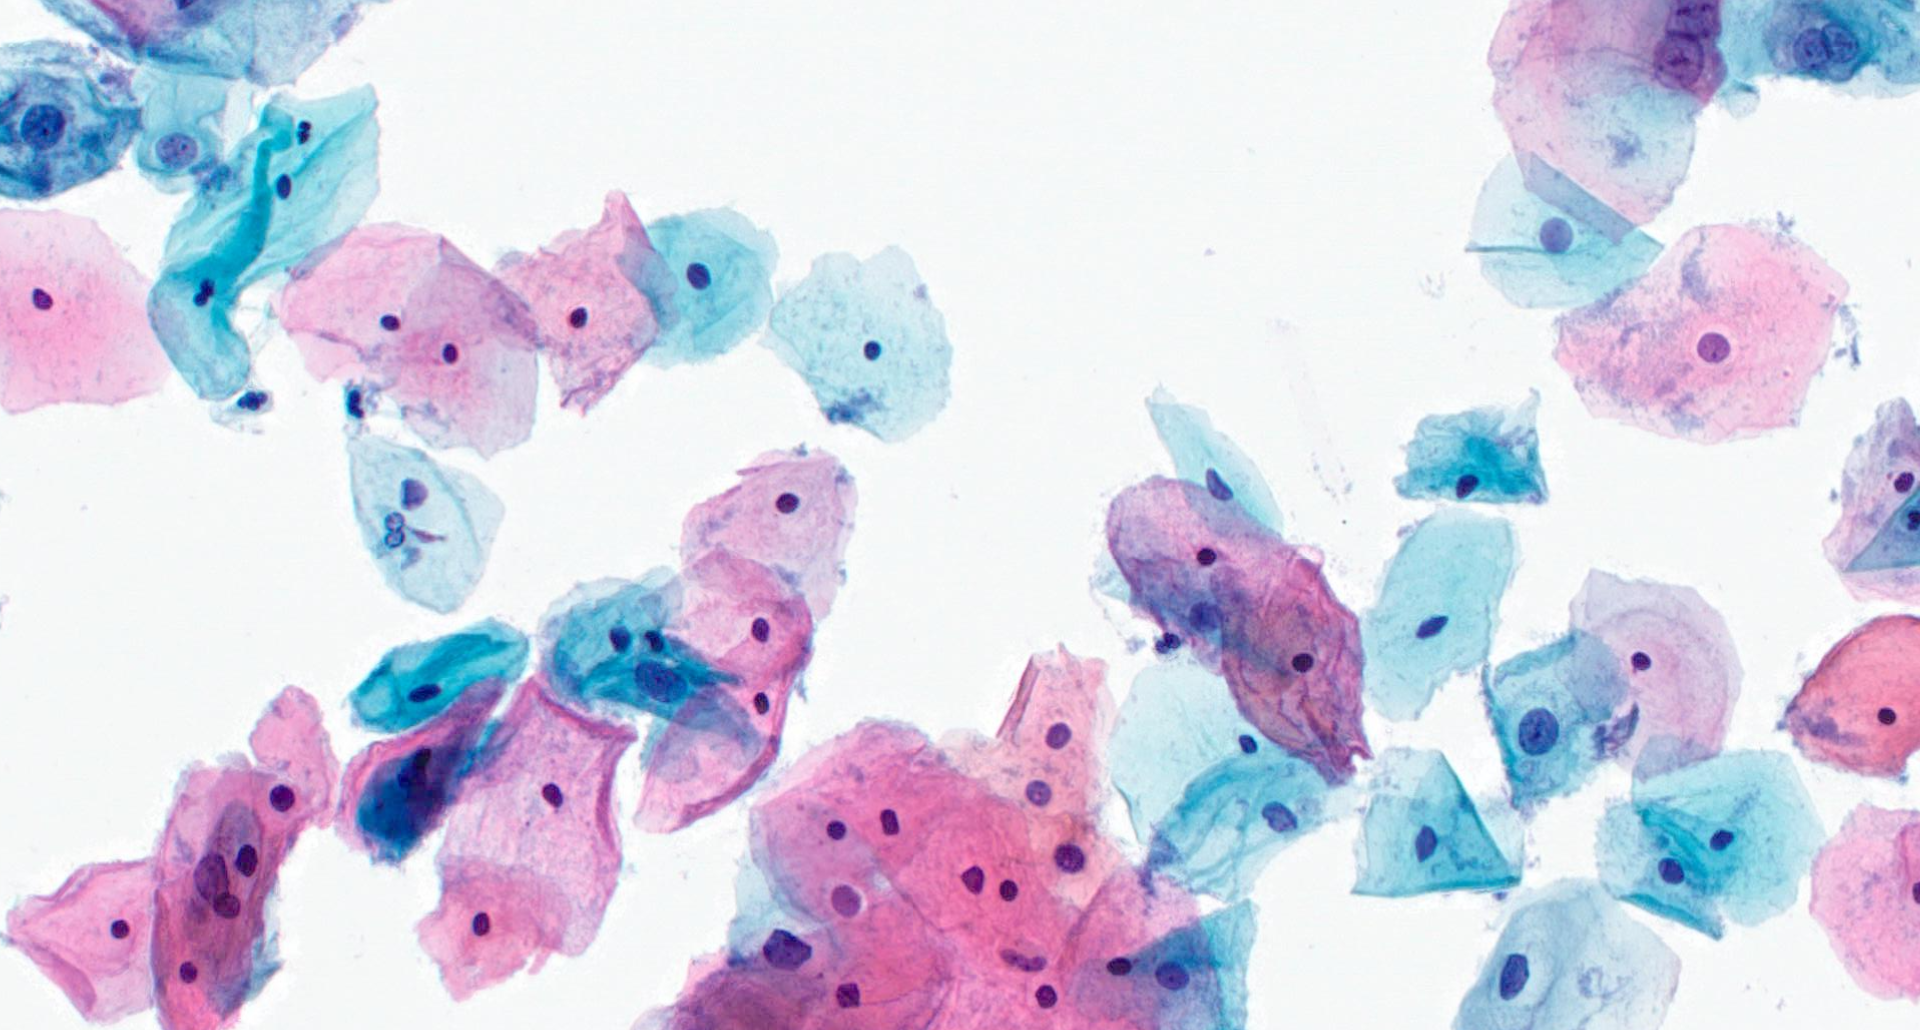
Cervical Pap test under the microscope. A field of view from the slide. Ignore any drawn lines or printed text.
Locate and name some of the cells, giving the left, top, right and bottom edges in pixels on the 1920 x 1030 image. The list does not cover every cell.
1. Intermediate squamous cell(s): left=90, top=2, right=266, bottom=227
2. Superficial squamous cell(s): left=496, top=534, right=799, bottom=800
3. Superficial squamous cell(s): left=1069, top=363, right=1401, bottom=789
4. Intermediate squamous cell(s): left=1442, top=606, right=1656, bottom=818
5. Superficial squamous cell(s): left=1446, top=101, right=1870, bottom=480